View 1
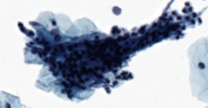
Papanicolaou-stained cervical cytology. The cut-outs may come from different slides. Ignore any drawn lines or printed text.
Read as neutrophil(s).
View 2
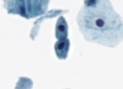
Read as parabasal cell(s).
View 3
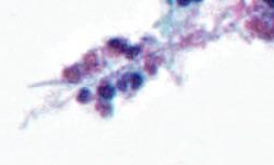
Seen here: Candida spp. (category: organism).
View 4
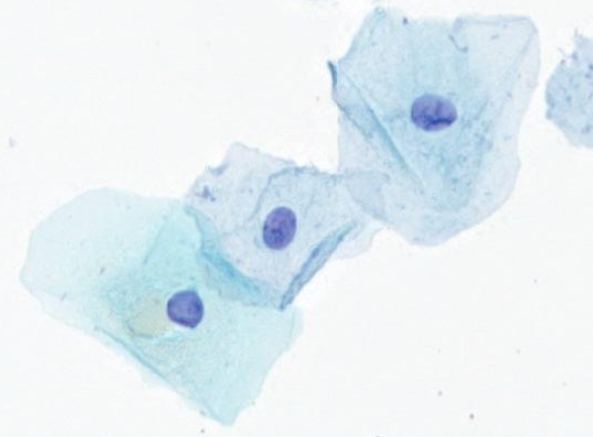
This shows intermediate squamous cell(s).
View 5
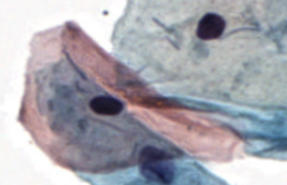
Interpretation: superficial squamous cell(s).
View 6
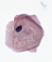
Read as superficial squamous cell(s).